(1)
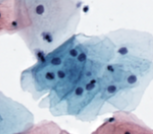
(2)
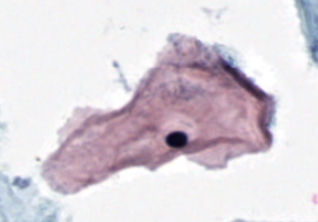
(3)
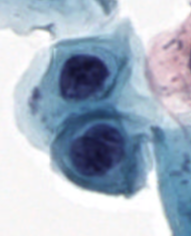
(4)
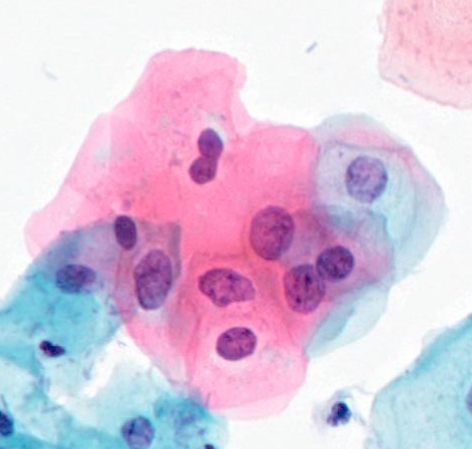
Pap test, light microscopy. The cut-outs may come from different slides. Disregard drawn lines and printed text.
Image 1: intermediate squamous cell(s)
Image 2: superficial squamous cell(s)
Image 3: low-grade squamous intraepithelial lesion (LSIL)
Image 4: low-grade squamous intraepithelial lesion (LSIL)